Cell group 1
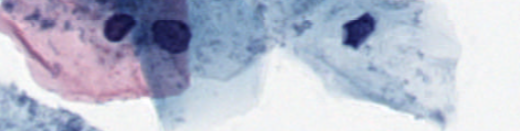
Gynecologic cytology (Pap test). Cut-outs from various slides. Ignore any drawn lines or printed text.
The finding here is superficial squamous cell(s).
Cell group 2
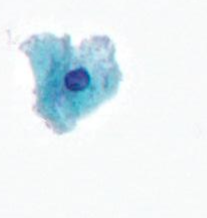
This shows shift in flora suggestive of bacterial vaginosis.
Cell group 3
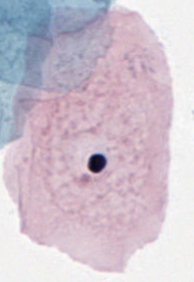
This shows superficial squamous cell(s).
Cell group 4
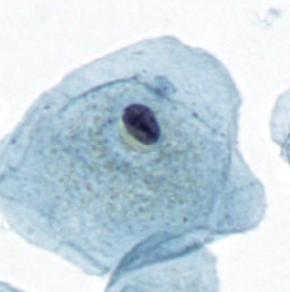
Intermediate squamous cell(s). Category: normal cellular component.